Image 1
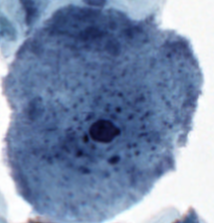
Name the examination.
Pap test, light microscopy.
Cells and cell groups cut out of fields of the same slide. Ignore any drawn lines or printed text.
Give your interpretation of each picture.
The finding here is Gardnerella vaginalis.
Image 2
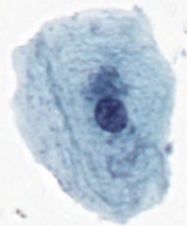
Intermediate squamous cell(s). Category: normal cellular component.